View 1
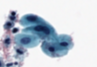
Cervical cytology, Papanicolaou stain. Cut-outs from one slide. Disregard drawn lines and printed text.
Finding: parabasal cell(s)
Category: normal cellular component
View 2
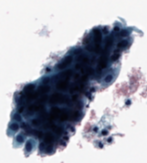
Finding: squamous metaplasia
Category: non-neoplastic finding
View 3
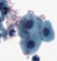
Finding: parabasal cell(s)
Category: normal cellular component
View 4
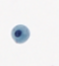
Finding: parabasal cell(s)
Category: normal cellular component